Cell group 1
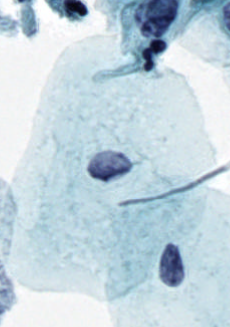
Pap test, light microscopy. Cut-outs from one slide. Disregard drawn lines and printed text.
Intermediate squamous cell(s).
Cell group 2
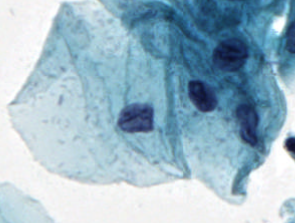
Intermediate squamous cell(s). Category: normal cellular component.
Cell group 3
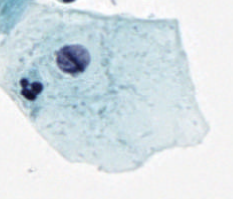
Interpretation: intermediate squamous cell(s).
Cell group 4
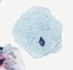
Intermediate squamous cell(s).
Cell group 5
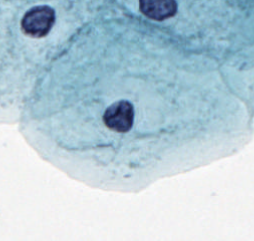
Interpretation: intermediate squamous cell(s).
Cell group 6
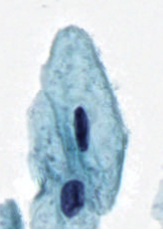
This shows intermediate squamous cell(s).
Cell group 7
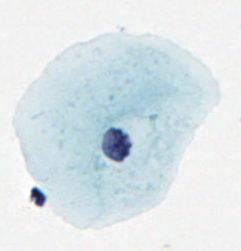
Intermediate squamous cell(s). Category: normal cellular component.
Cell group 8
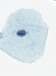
Intermediate squamous cell(s).